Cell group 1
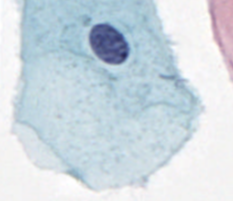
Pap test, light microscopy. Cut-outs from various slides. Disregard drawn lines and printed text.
Intermediate squamous cell(s).
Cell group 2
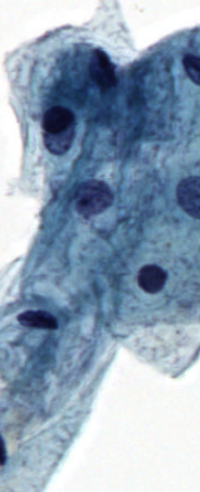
Seen here: intermediate squamous cell(s) (category: normal cellular component).
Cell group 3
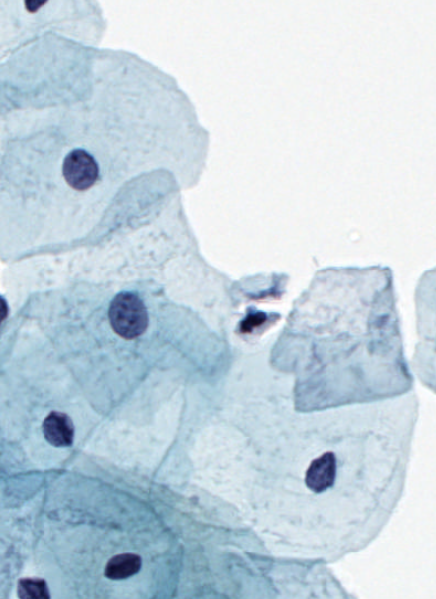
Seen here: intermediate squamous cell(s) (category: normal cellular component).
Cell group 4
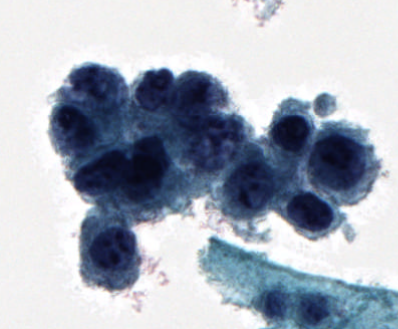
Read as high-grade squamous intraepithelial lesion (HSIL).
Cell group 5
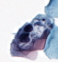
Read as LSIL.